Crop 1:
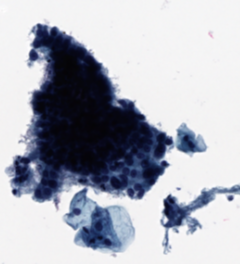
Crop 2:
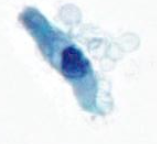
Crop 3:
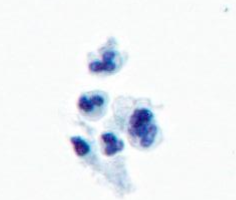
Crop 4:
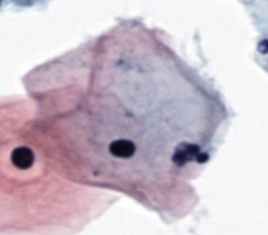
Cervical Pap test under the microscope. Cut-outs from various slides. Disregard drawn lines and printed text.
Crop 1: endocervical cell(s)
Crop 2: endocervical cell(s)
Crop 3: neutrophil(s)
Crop 4: superficial squamous cell(s)